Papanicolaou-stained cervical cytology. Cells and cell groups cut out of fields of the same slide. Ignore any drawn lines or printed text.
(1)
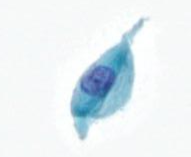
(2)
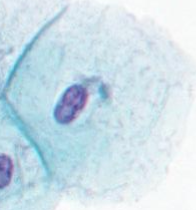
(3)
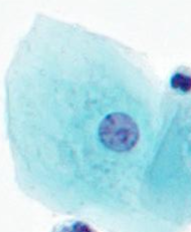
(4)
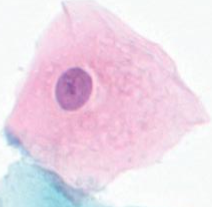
{"image_1": "squamous metaplasia", "image_2": "intermediate squamous cell(s)", "image_3": "intermediate squamous cell(s)", "image_4": "keratotic change"}